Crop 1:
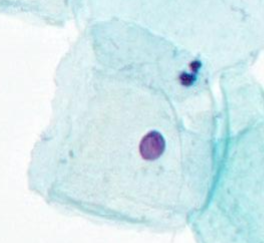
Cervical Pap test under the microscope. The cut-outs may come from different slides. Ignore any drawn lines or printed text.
Read as intermediate squamous cell(s).
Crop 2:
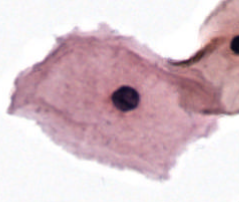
This shows superficial squamous cell(s).
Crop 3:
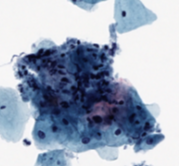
Squamous cell(s) with repair. Category: non-neoplastic finding.
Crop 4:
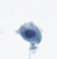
Seen here: parabasal cell(s) (category: normal cellular component).
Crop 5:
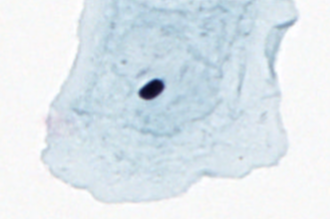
The finding here is superficial squamous cell(s).
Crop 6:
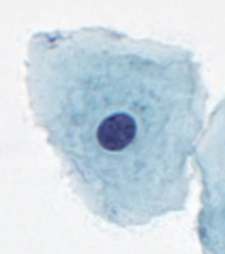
Intermediate squamous cell(s).
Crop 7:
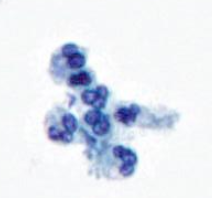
Neutrophil(s).
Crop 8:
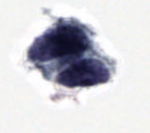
Read as HSIL.